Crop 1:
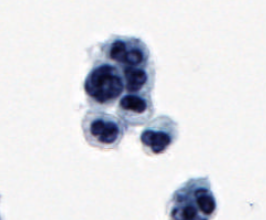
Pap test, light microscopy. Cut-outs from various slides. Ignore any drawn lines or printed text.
This shows neutrophil(s).
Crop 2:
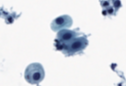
Squamous metaplasia.